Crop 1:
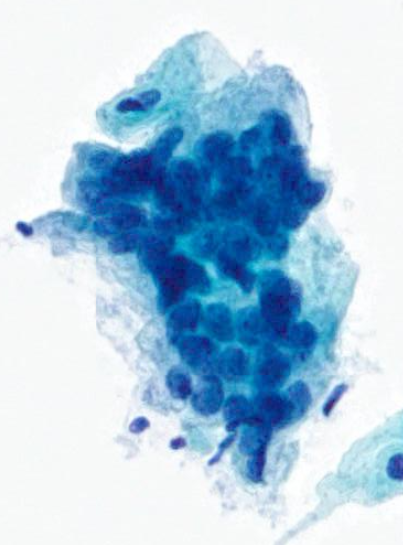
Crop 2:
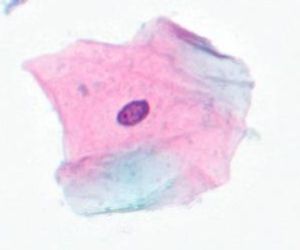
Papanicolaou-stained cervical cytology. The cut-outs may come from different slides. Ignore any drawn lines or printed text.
Crop 1: endocervical glandular cell(s)
Crop 2: superficial squamous cell(s)